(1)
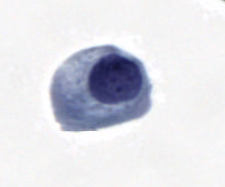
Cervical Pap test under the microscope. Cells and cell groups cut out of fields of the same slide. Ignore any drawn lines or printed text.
Interpretation: parabasal cell(s).
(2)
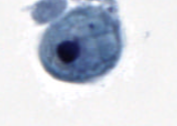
Seen here: parabasal cell(s) (category: normal cellular component).
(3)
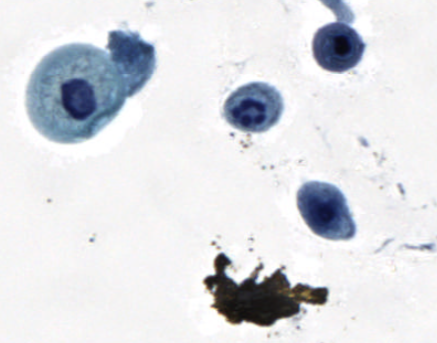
This shows parabasal cell(s).
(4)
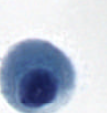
The finding here is parabasal cell(s).
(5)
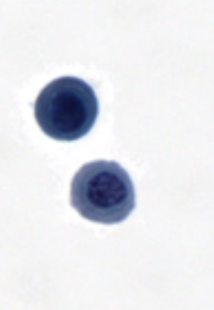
Seen here: parabasal cell(s) (category: normal cellular component).
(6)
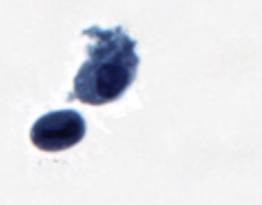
Parabasal cell(s). Category: normal cellular component.
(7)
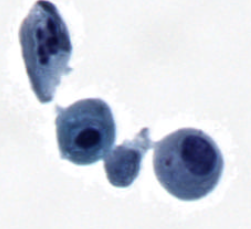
Parabasal cell(s). Category: normal cellular component.
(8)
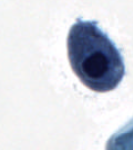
Interpretation: parabasal cell(s).